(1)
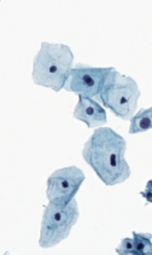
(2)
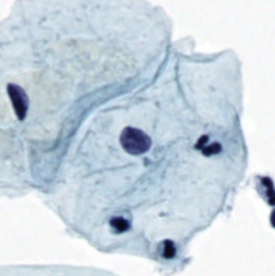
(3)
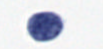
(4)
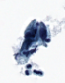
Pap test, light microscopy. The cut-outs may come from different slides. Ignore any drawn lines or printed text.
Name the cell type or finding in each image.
Image 1: superficial squamous cell(s)
Image 2: intermediate squamous cell(s)
Image 3: lymphocyte(s)
Image 4: high-grade squamous intraepithelial lesion (HSIL)